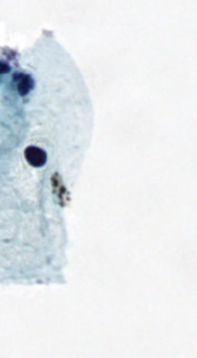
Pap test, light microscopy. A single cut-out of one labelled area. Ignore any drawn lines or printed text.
This shows superficial squamous cell(s).